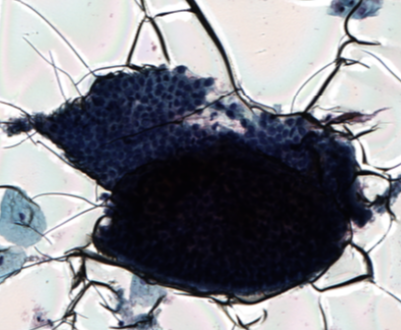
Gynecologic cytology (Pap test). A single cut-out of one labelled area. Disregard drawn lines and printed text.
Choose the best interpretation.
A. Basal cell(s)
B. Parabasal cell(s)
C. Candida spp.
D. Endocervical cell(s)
D. Endocervical cell(s)